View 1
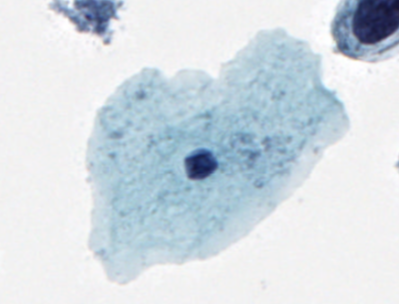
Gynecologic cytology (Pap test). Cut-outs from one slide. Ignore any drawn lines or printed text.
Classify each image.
Seen here: superficial squamous cell(s) (category: normal cellular component).
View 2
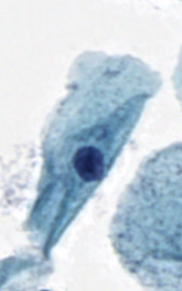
Seen here: intermediate squamous cell(s) (category: normal cellular component).
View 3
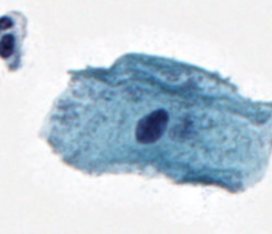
Read as intermediate squamous cell(s).
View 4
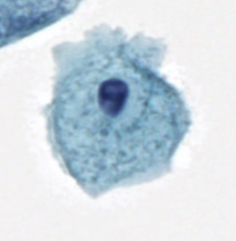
Intermediate squamous cell(s).
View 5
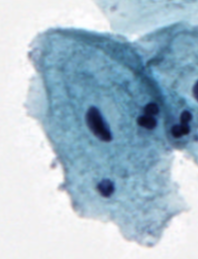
The finding here is superficial squamous cell(s).